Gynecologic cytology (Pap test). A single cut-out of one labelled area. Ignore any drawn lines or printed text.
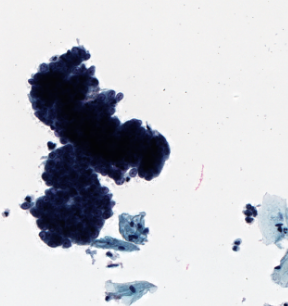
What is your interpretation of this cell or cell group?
This shows atypical glandular cells, favor neoplastic.